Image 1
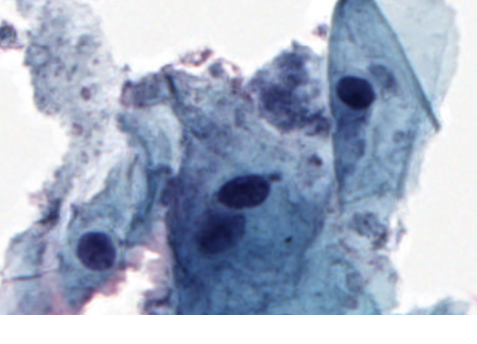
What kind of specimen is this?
Gynecologic cytology (Pap test).
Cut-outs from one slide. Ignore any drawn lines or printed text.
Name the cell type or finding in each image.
Interpretation: Gardnerella vaginalis (shift in flora suggestive of bacterial vaginosis).
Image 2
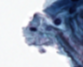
Gardnerella vaginalis (shift in flora suggestive of bacterial vaginosis).
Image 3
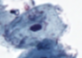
Interpretation: Gardnerella vaginalis (shift in flora suggestive of bacterial vaginosis).
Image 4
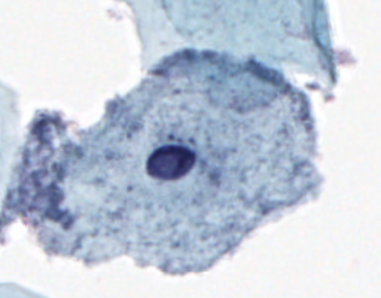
Gardnerella vaginalis (shift in flora suggestive of bacterial vaginosis). Category: organism.
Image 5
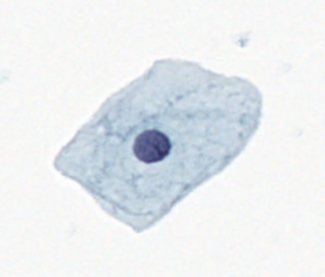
Interpretation: intermediate squamous cell(s).
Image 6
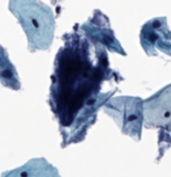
Seen here: Gardnerella vaginalis (shift in flora suggestive of bacterial vaginosis) (category: organism).
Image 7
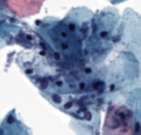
This shows Gardnerella vaginalis (shift in flora suggestive of bacterial vaginosis).
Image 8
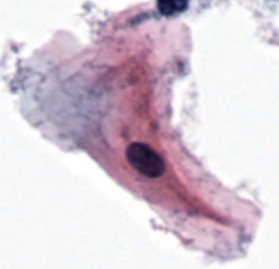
Superficial squamous cell(s).